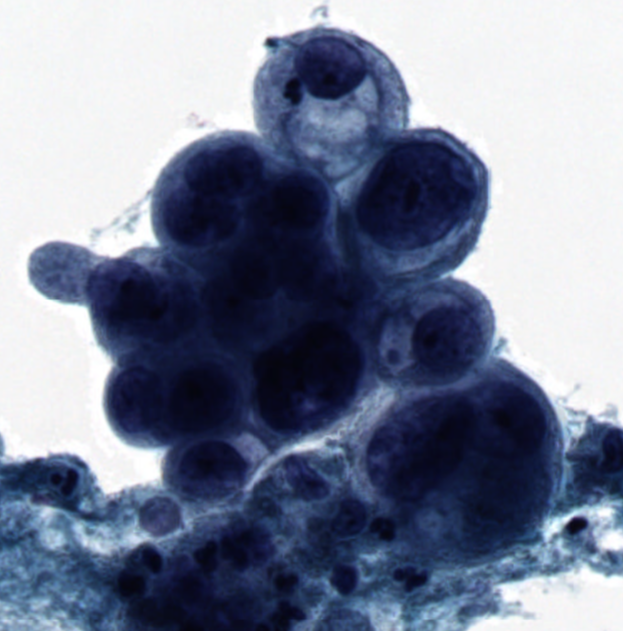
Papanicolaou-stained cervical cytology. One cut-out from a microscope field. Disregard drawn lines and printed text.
Interpretation: adenocarcinoma in situ (AIS).